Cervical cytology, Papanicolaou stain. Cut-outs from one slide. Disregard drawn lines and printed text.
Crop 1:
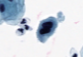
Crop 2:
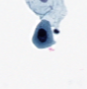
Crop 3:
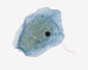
Crop 1: ASC-H
Crop 2: ASC-H
Crop 3: pregnancy-associated change